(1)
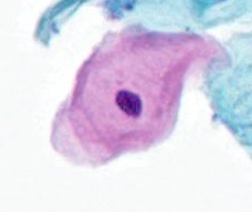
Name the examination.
Cervical Pap test under the microscope.
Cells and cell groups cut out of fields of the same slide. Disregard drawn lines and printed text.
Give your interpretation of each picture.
The finding here is superficial squamous cell(s).
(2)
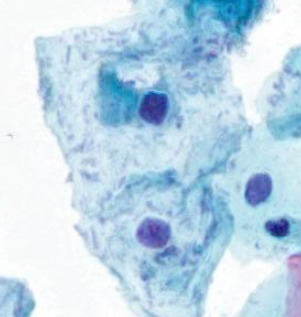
The finding here is Gardnerella vaginalis (shift in flora suggestive of bacterial vaginosis).
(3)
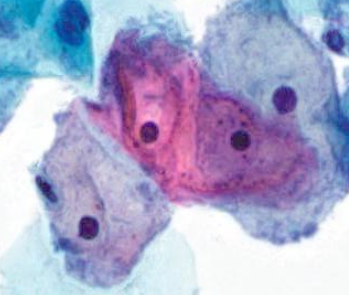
The finding here is superficial squamous cell(s).
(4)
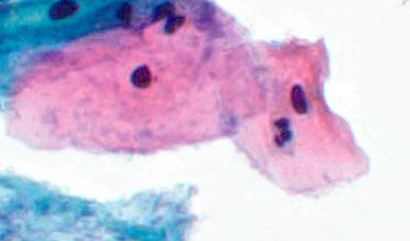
Seen here: superficial squamous cell(s) (category: normal cellular component).
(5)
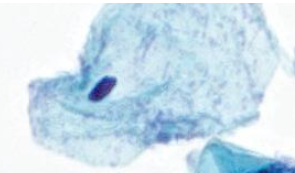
Seen here: Gardnerella vaginalis (shift in flora suggestive of bacterial vaginosis) (category: organism).